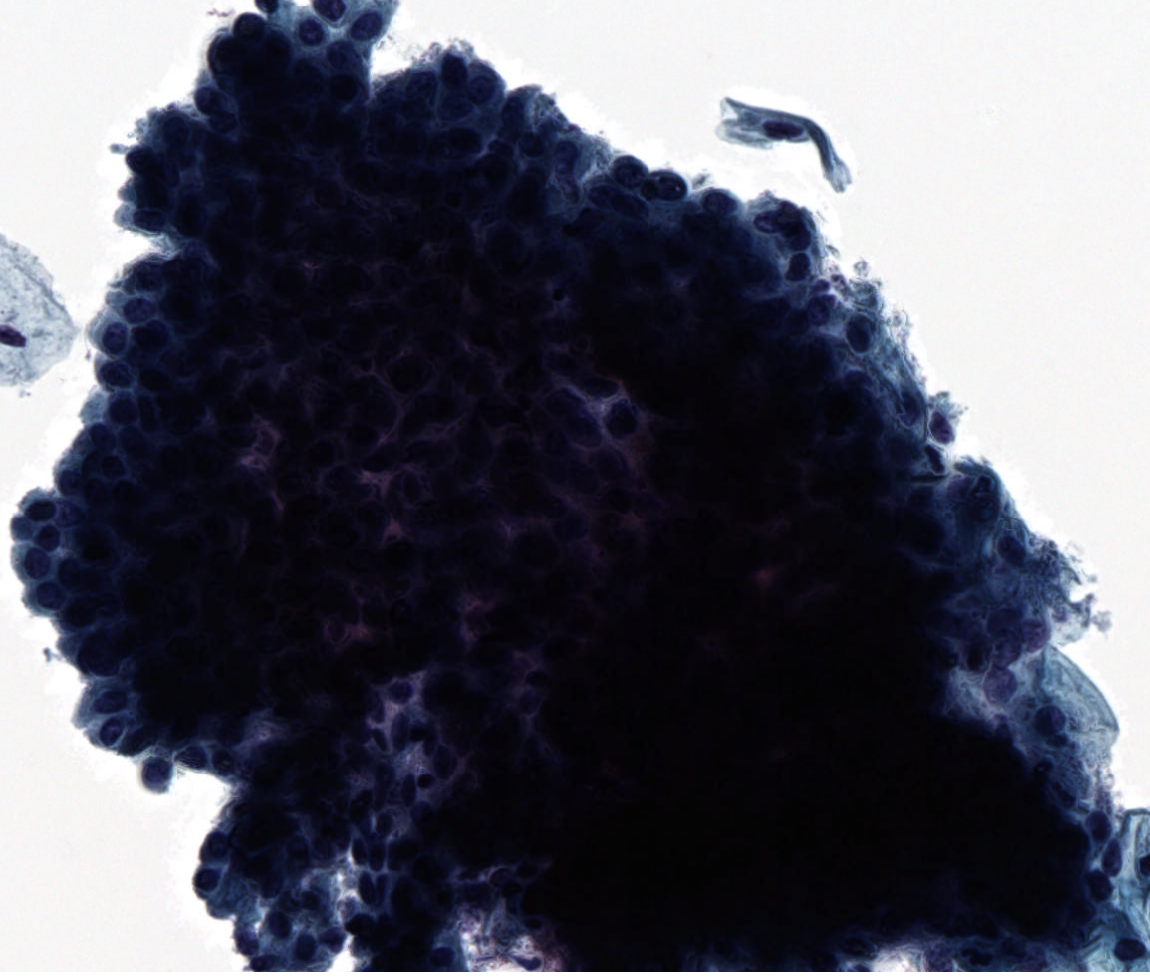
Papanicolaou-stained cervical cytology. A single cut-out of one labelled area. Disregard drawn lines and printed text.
Finding: low-grade squamous intraepithelial lesion (LSIL)
Category: epithelial cell abnormality, squamous